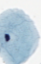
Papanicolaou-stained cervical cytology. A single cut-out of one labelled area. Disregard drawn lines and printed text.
Finding: superficial squamous cell(s)
Category: normal cellular component